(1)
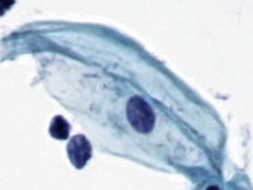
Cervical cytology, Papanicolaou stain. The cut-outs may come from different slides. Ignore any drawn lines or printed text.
Seen here: intermediate squamous cell(s) (category: normal cellular component).
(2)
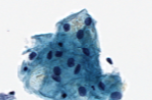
Intermediate squamous cell(s).
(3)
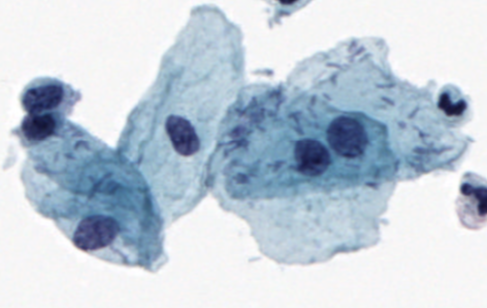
Seen here: intermediate squamous cell(s) (category: normal cellular component).